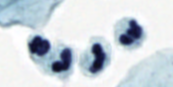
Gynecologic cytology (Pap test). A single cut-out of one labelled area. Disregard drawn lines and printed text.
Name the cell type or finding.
The finding here is polymorphonuclear neutrophil(s).